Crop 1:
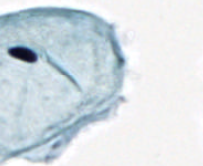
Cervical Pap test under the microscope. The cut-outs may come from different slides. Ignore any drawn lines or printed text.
Finding: superficial squamous cell(s)
Category: normal cellular component
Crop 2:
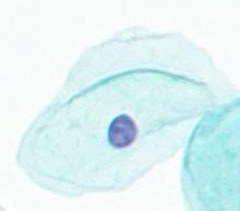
Finding: intermediate squamous cell(s)
Category: normal cellular component
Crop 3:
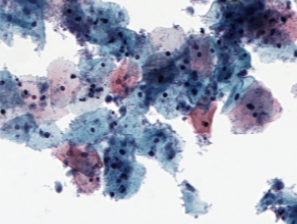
Finding: Gardnerella vaginalis
Category: organism
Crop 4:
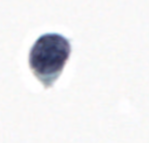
Finding: basal cell(s)
Category: normal cellular component
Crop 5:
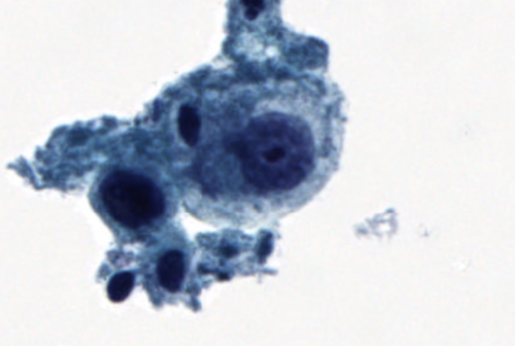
Finding: ASC-H
Category: epithelial cell abnormality, squamous